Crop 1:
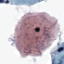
Gynecologic cytology (Pap test).
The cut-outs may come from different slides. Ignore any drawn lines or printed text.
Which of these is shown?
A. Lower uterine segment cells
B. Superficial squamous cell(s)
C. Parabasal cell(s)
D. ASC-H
B. Superficial squamous cell(s)
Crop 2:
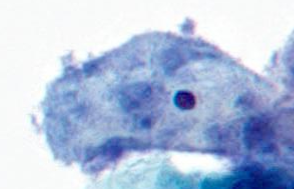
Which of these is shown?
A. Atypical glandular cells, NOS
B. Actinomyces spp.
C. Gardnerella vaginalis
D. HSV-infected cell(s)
C. Gardnerella vaginalis
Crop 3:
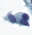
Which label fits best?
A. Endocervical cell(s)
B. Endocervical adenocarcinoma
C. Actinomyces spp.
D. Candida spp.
A. Endocervical cell(s)